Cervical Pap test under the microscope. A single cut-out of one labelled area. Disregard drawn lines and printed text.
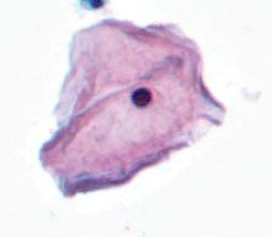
Seen here: superficial squamous cell(s) (category: normal cellular component).